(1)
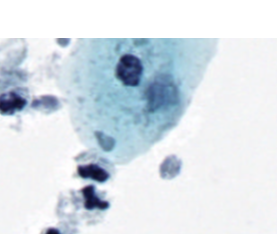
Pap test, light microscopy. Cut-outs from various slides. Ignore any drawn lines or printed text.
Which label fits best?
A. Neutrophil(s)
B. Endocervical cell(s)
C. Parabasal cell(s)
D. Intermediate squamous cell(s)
D. Intermediate squamous cell(s)
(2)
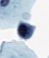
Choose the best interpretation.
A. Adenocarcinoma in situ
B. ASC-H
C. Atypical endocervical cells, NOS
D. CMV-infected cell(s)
B. ASC-H
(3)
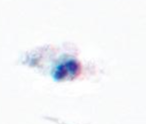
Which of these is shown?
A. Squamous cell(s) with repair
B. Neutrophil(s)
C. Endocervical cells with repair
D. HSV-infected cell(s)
B. Neutrophil(s)